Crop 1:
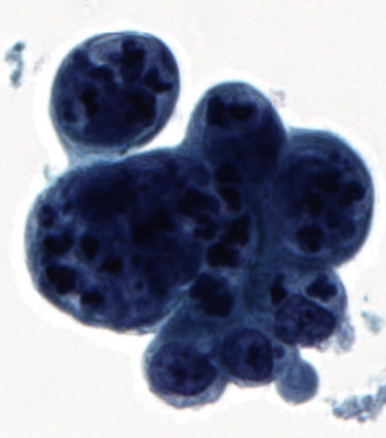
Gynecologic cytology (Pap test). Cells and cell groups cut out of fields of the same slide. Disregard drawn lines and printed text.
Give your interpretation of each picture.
Atypical glandular cells, favor neoplastic (AGC-FN). Category: epithelial cell abnormality, glandular.
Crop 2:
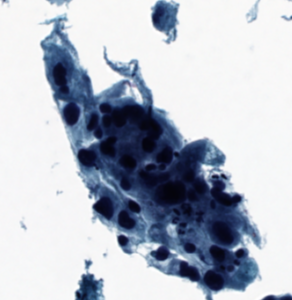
This shows high-grade squamous intraepithelial lesion (HSIL).
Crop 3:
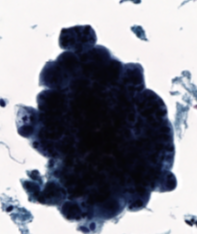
Adenocarcinoma in situ (AIS).
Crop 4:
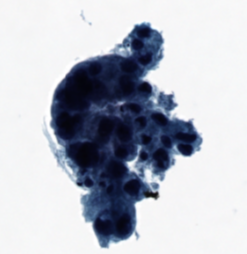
High-grade squamous intraepithelial lesion (HSIL). Category: epithelial cell abnormality, squamous.
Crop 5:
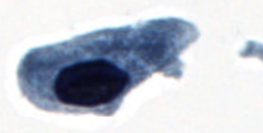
Interpretation: atypical squamous cells, cannot exclude HSIL (ASC-H).